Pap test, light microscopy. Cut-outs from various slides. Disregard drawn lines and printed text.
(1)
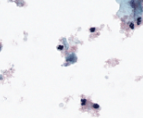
Finding: Trichomonas vaginalis
Category: organism
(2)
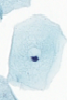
Finding: superficial squamous cell(s)
Category: normal cellular component
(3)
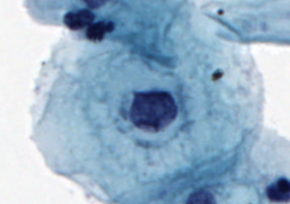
Finding: intermediate squamous cell(s)
Category: normal cellular component
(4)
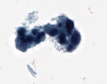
Finding: high-grade squamous intraepithelial lesion (HSIL)
Category: epithelial cell abnormality, squamous
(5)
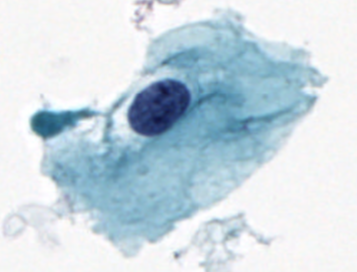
Finding: atypical squamous cells of undetermined significance (ASC-US)
Category: epithelial cell abnormality, squamous